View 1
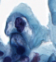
Cervical Pap test under the microscope.
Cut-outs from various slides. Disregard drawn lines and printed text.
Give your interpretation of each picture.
This shows LSIL.
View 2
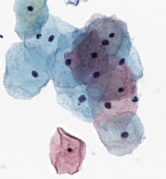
Seen here: superficial squamous cell(s) (category: normal cellular component).
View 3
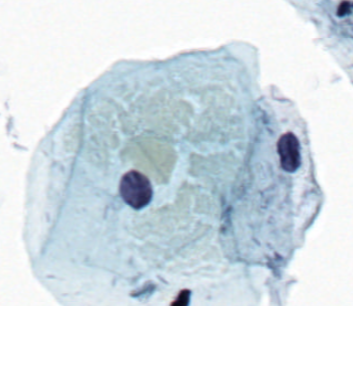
Interpretation: intermediate squamous cell(s).
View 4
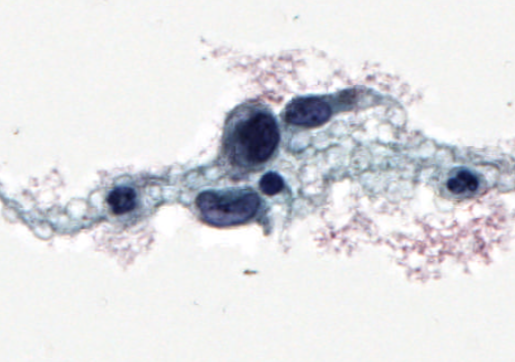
Interpretation: high-grade squamous intraepithelial lesion (HSIL).
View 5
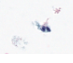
The finding here is polymorphonuclear neutrophil(s).